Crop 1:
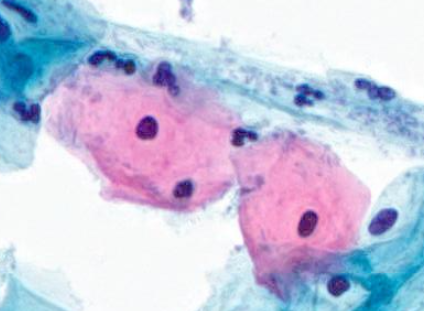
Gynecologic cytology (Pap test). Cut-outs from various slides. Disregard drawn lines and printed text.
Seen here: superficial squamous cell(s) (category: normal cellular component).
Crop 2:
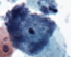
Interpretation: shift in flora suggestive of bacterial vaginosis.
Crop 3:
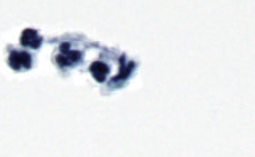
Interpretation: polymorphonuclear neutrophil(s).
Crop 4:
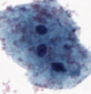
This shows shift in flora suggestive of bacterial vaginosis.
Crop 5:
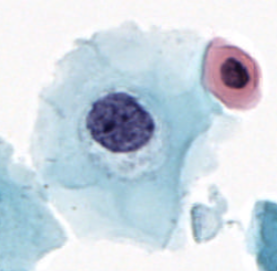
Seen here: low-grade squamous intraepithelial lesion (LSIL) (category: epithelial cell abnormality, squamous).